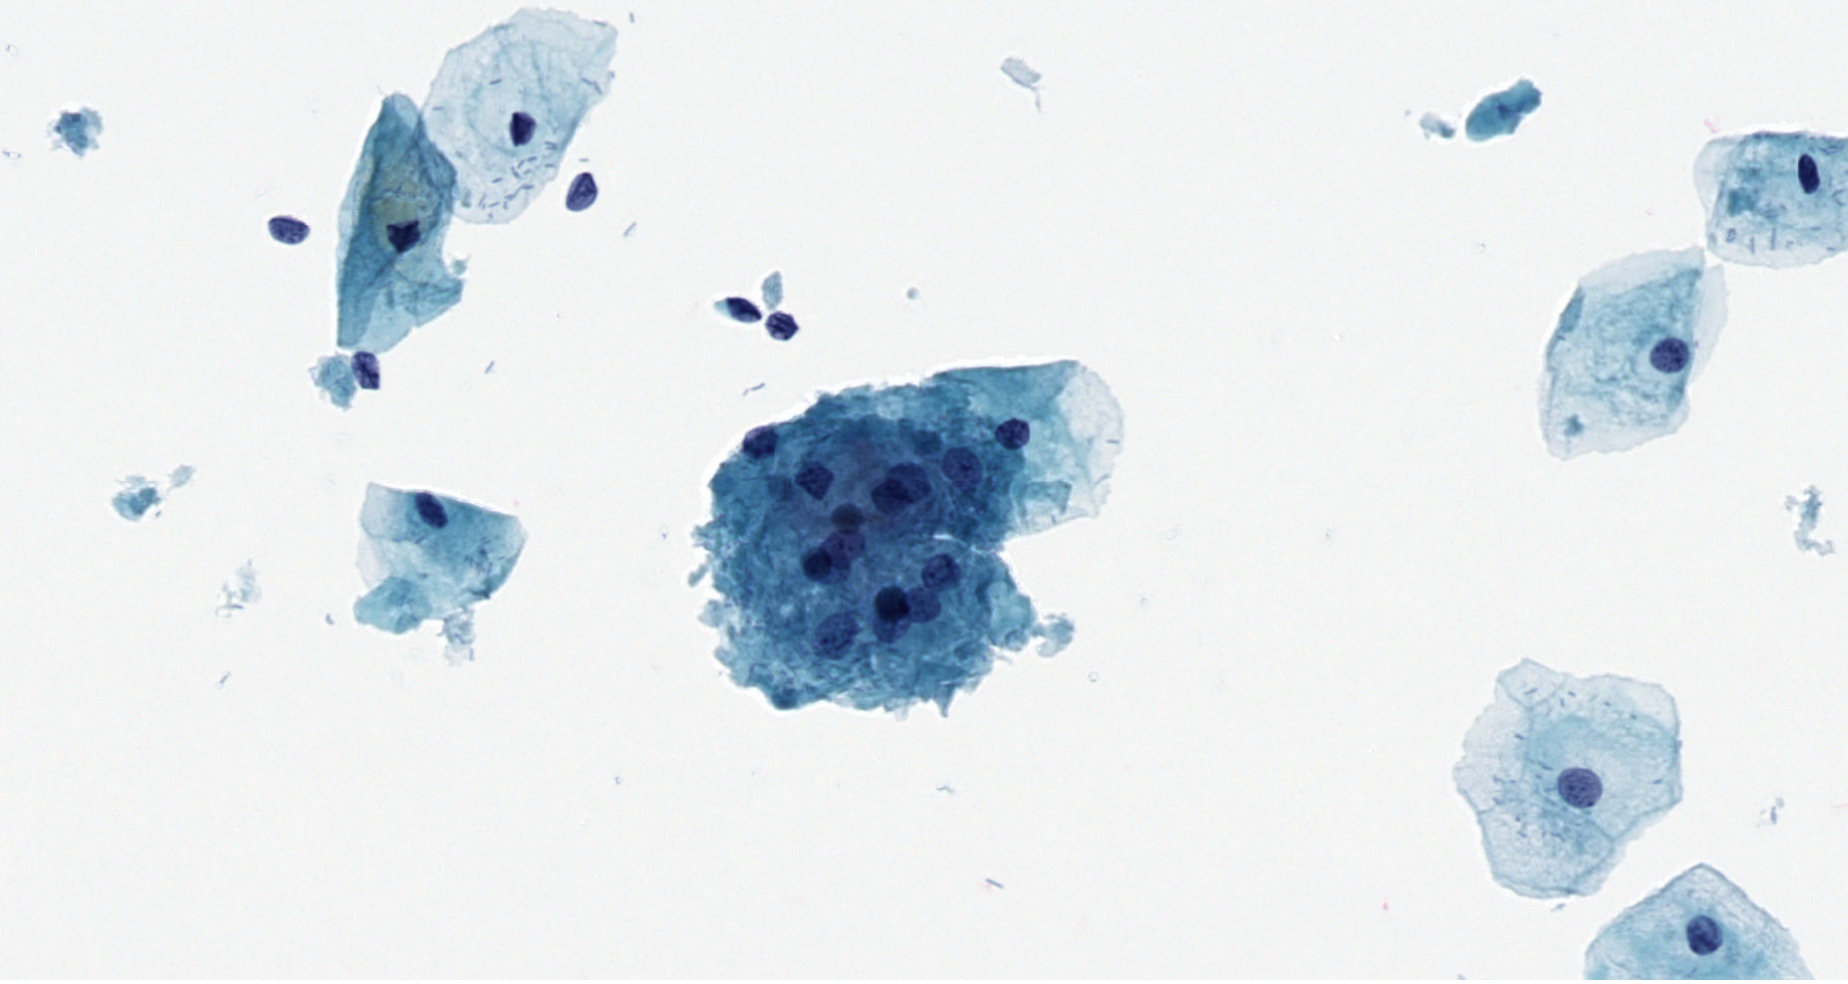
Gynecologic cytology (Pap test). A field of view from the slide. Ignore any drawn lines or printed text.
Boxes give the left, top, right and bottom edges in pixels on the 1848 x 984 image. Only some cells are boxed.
1. Intermediate squamous cell(s): left=390, top=5, right=651, bottom=259
2. Intermediate squamous cell(s): left=1424, top=639, right=1726, bottom=921